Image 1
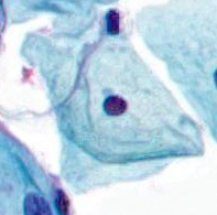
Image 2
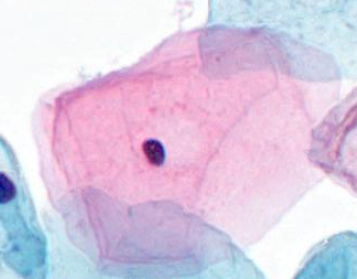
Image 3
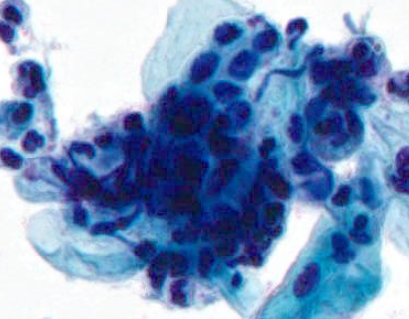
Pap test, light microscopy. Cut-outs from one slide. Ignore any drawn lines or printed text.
Image 1: superficial squamous cell(s)
Image 2: superficial squamous cell(s)
Image 3: endocervical glandular cell(s)